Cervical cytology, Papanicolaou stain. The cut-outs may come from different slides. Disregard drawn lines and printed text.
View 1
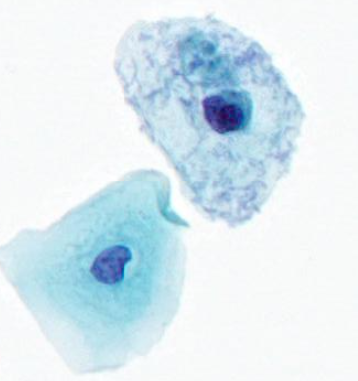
Intermediate squamous cell(s).
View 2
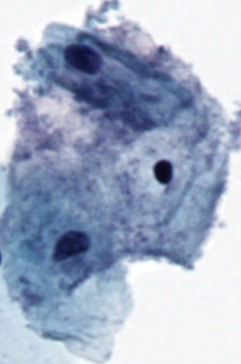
Gardnerella vaginalis. Category: organism.
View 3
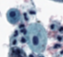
Parabasal cell(s). Category: normal cellular component.
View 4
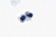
This shows neutrophil(s).
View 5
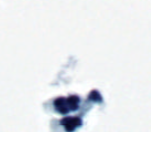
The finding here is neutrophil(s).
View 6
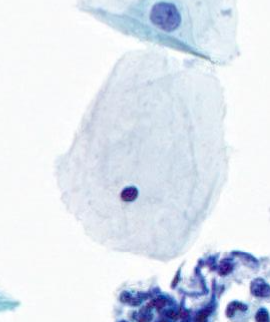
Interpretation: superficial squamous cell(s).